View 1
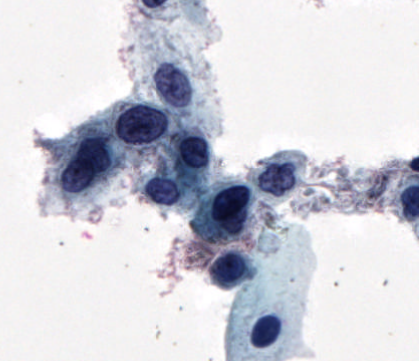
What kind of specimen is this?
Pap test, light microscopy.
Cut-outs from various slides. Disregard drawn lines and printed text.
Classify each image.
This shows ASC-H.
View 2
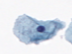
This shows superficial squamous cell(s).
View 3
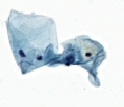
Read as intermediate squamous cell(s).
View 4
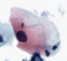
Interpretation: ASC-US.
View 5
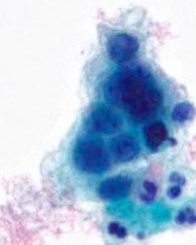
The finding here is high-grade squamous intraepithelial lesion (HSIL).